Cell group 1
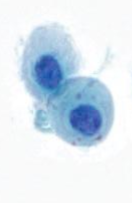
Papanicolaou-stained cervical cytology.
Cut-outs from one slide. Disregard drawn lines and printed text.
Finding: parabasal cell(s)
Category: normal cellular component
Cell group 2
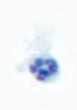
Finding: neutrophil(s)
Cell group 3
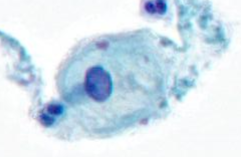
Finding: ASC-US
Category: epithelial cell abnormality, squamous
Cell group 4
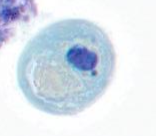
Finding: squamous cell(s) with repair
Category: non-neoplastic finding
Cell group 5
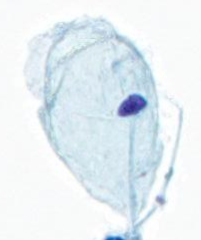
Finding: intermediate squamous cell(s)
Category: normal cellular component
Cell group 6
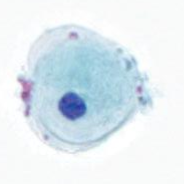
Finding: intermediate squamous cell(s)
Category: normal cellular component
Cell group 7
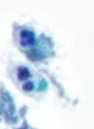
Finding: neutrophil(s)
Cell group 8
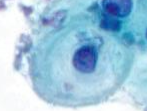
Finding: squamous metaplasia
Category: non-neoplastic finding